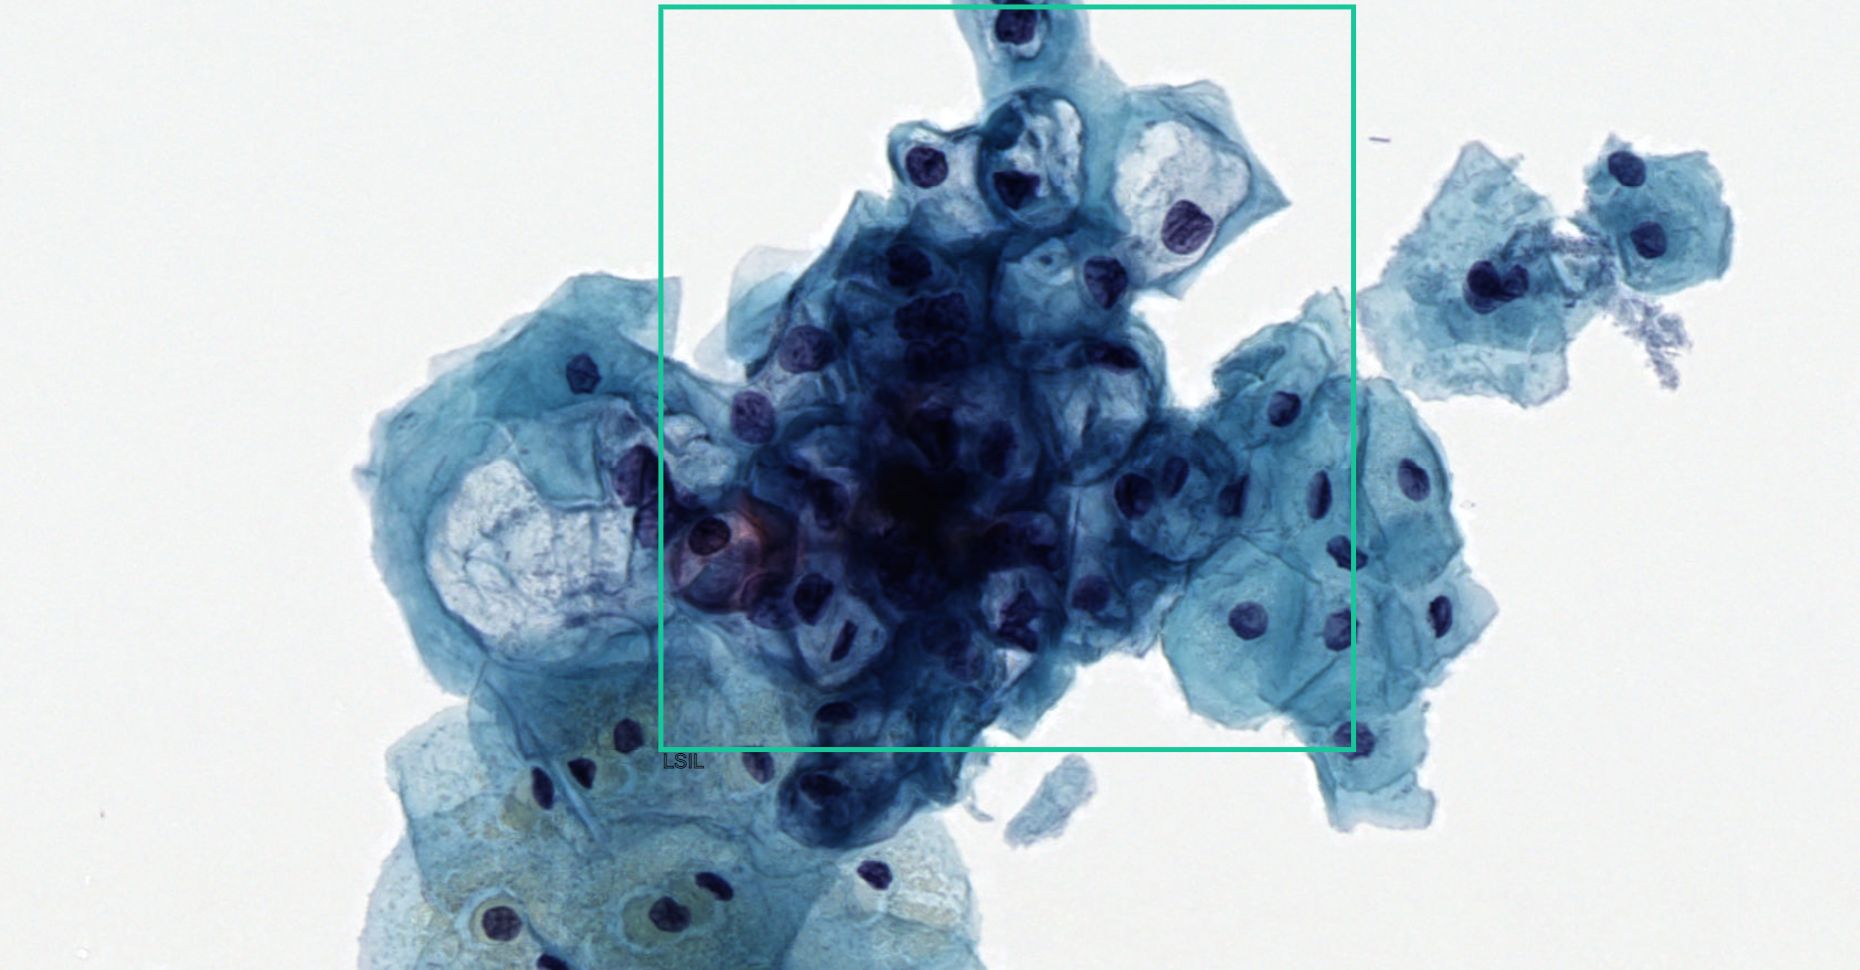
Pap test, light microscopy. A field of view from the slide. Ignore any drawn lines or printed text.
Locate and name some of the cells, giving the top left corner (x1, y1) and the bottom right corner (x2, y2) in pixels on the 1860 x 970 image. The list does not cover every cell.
1. Low-grade squamous intraepithelial lesion (LSIL): x1=661, y1=7, x2=1354, y2=750